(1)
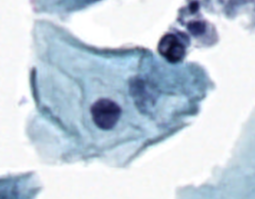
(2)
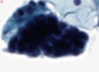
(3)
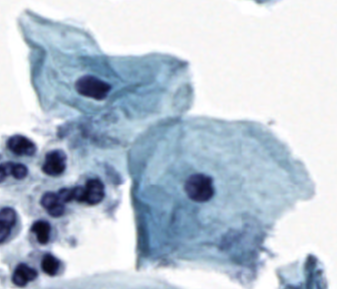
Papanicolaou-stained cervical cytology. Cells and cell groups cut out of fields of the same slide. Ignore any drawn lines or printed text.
Image 1: superficial squamous cell(s)
Image 2: endocervical glandular cell(s)
Image 3: superficial squamous cell(s)